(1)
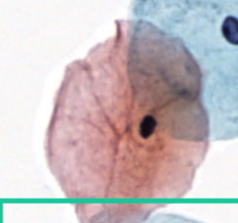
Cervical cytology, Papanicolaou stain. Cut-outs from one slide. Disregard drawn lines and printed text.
Finding: superficial squamous cell(s)
Category: normal cellular component
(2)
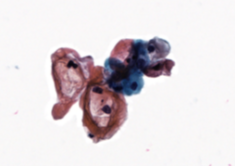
Finding: low-grade squamous intraepithelial lesion (LSIL)
Category: epithelial cell abnormality, squamous
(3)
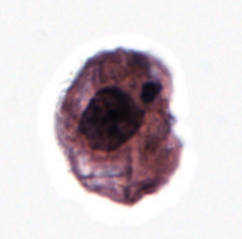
Finding: low-grade squamous intraepithelial lesion (LSIL)
Category: epithelial cell abnormality, squamous